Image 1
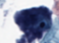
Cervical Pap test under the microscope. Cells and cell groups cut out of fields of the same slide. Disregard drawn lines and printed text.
The finding here is Gardnerella vaginalis.
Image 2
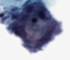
Gardnerella vaginalis.
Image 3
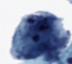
Seen here: Gardnerella vaginalis (category: organism).